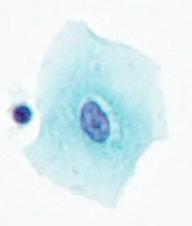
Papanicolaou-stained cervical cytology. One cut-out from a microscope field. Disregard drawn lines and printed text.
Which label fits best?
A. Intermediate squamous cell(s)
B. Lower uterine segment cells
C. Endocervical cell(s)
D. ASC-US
A. Intermediate squamous cell(s)